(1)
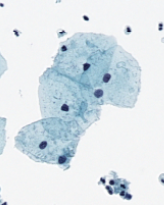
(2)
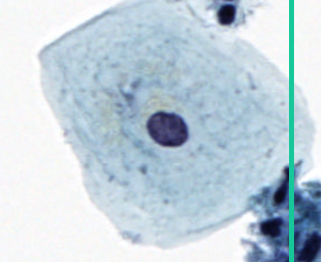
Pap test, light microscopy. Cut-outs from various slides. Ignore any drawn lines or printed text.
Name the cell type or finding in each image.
Image 1: intermediate squamous cell(s)
Image 2: intermediate squamous cell(s)